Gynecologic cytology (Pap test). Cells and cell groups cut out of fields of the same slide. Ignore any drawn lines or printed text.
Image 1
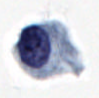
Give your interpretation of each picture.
Interpretation: ASC-H.
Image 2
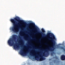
Endometrial cells.
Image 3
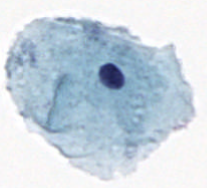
This shows intermediate squamous cell(s).
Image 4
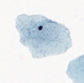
Read as superficial squamous cell(s).
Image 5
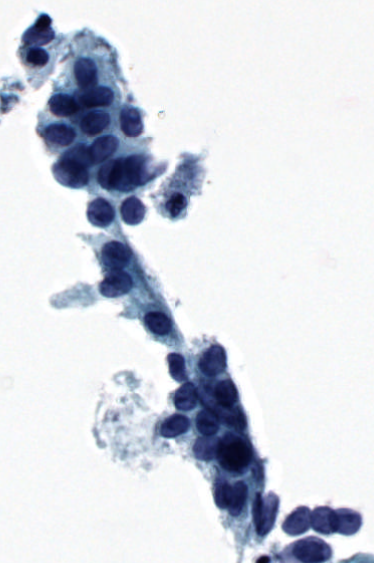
This shows HSIL.
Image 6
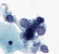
This shows ASC-H.
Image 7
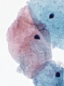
Interpretation: superficial squamous cell(s).
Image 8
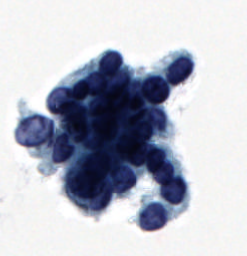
HSIL.